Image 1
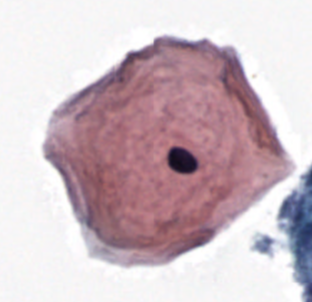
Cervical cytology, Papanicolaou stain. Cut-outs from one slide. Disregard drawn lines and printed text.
{"finding": "superficial squamous cell(s)", "category": "normal cellular component"}
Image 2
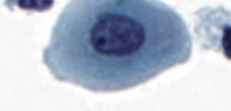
{"finding": "ASC-US", "category": "epithelial cell abnormality, squamous"}
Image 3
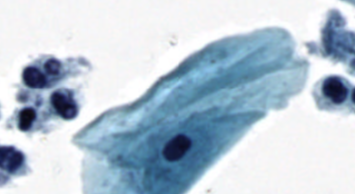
{"finding": "superficial squamous cell(s)", "category": "normal cellular component"}
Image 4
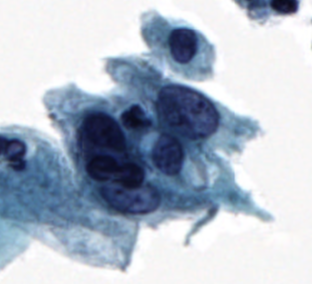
{"finding": "endocervical cell(s)", "category": "normal cellular component"}